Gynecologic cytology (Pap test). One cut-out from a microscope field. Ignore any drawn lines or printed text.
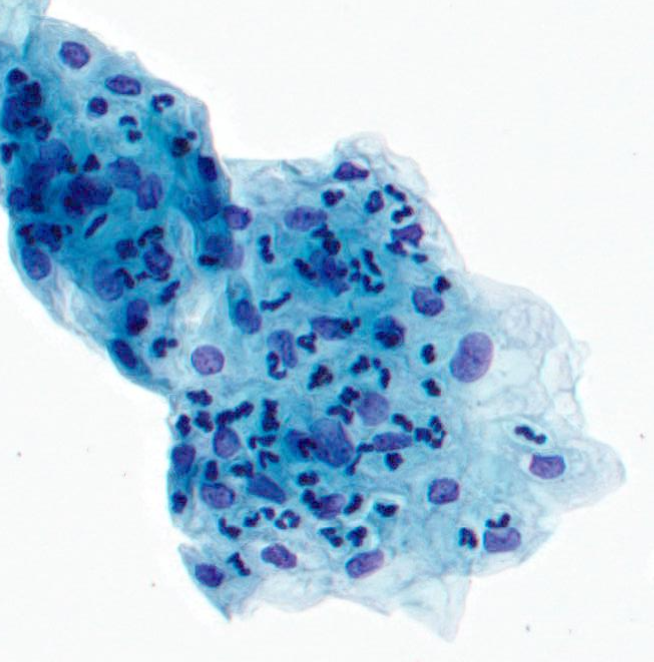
Seen here: intermediate squamous cell(s) (category: normal cellular component).